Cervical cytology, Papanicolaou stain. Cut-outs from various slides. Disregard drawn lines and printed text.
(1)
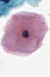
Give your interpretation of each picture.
Superficial squamous cell(s).
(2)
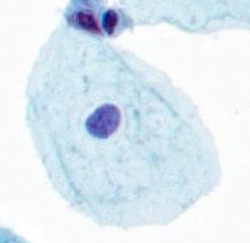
Intermediate squamous cell(s). Category: normal cellular component.
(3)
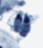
Endocervical glandular cell(s). Category: normal cellular component.
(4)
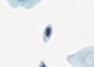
Seen here: endocervical glandular cell(s) (category: normal cellular component).
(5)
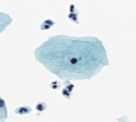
The finding here is intermediate squamous cell(s).
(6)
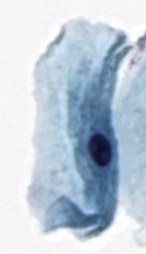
Read as intermediate squamous cell(s).